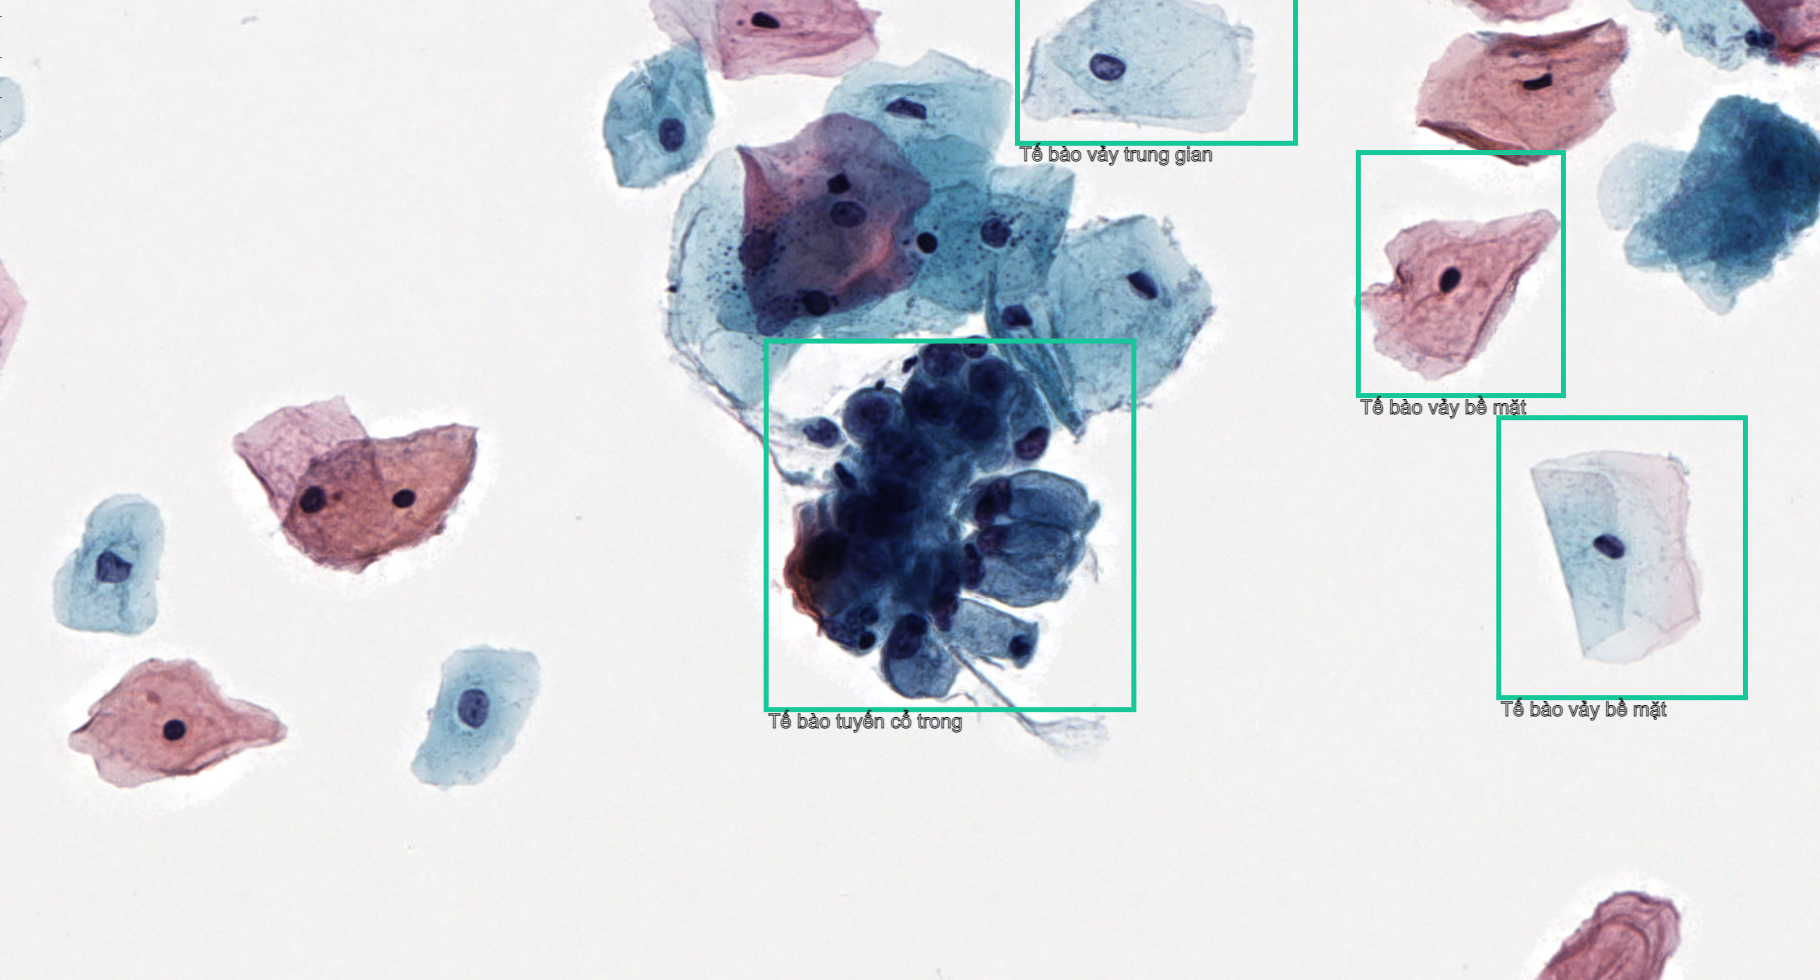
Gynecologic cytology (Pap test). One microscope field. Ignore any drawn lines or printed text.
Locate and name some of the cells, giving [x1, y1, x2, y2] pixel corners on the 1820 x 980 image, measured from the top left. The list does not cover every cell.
1. Intermediate squamous cell(s): [44, 474, 200, 630]
2. Superficial squamous cell(s): [47, 653, 308, 800]
3. Superficial squamous cell(s): [228, 386, 492, 585]
4. Intermediate squamous cell(s): [353, 635, 581, 820]
5. Intermediate squamous cell(s): [568, 16, 748, 198]
6. Endocervical cell(s): [766, 341, 1134, 710]
7. Intermediate squamous cell(s): [889, 162, 1094, 320]
8. Intermediate squamous cell(s): [1017, 0, 1296, 143]
9. Superficial squamous cell(s): [1358, 153, 1563, 396]
10. Superficial squamous cell(s): [1499, 418, 1745, 698]